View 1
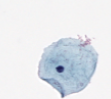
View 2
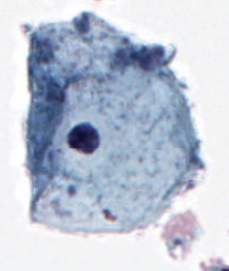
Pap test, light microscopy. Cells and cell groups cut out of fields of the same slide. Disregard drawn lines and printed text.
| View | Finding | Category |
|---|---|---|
| 1 | intermediate squamous cell(s) | normal cellular component |
| 2 | intermediate squamous cell(s) | normal cellular component |